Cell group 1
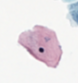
Papanicolaou-stained cervical cytology.
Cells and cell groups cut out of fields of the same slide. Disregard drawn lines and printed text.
Finding: superficial squamous cell(s)
Category: normal cellular component
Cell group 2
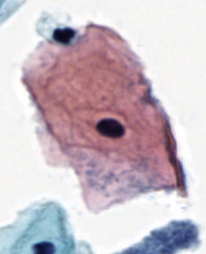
Finding: superficial squamous cell(s)
Category: normal cellular component
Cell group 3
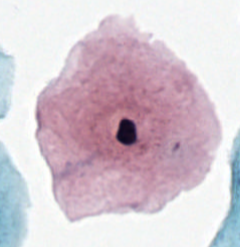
Finding: superficial squamous cell(s)
Category: normal cellular component
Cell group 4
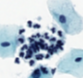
Finding: neutrophil(s)
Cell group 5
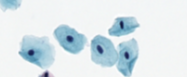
Finding: intermediate squamous cell(s)
Category: normal cellular component
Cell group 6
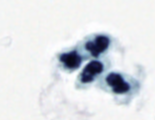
Finding: neutrophil(s)